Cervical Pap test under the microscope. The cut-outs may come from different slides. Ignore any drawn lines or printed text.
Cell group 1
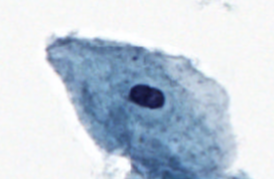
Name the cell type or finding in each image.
Interpretation: intermediate squamous cell(s).
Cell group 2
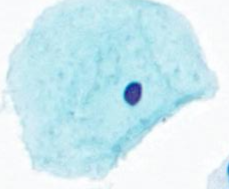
Read as superficial squamous cell(s).
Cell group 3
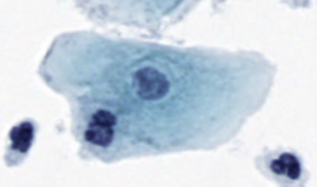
Read as intermediate squamous cell(s).
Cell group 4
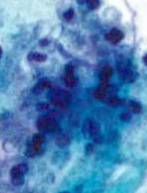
This shows polymorphonuclear neutrophil(s).
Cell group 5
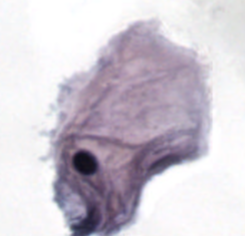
The finding here is superficial squamous cell(s).
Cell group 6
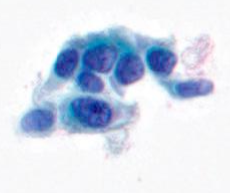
HSIL.
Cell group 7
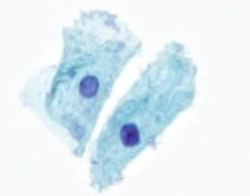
Intermediate squamous cell(s).
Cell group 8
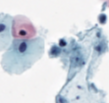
Seen here: Trichomonas vaginalis (category: organism).